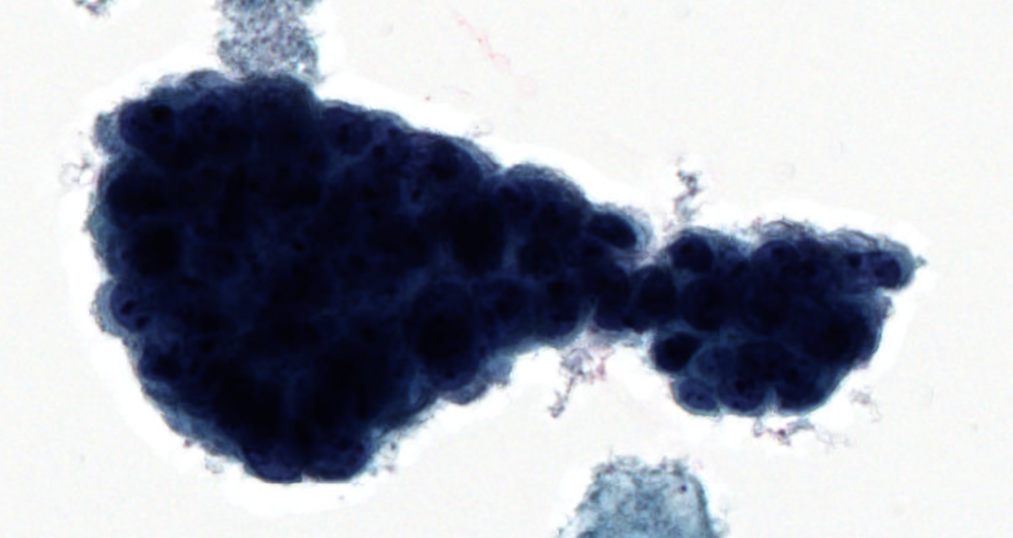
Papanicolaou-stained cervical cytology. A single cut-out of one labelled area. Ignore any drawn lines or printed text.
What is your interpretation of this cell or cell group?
This shows endometrial cells.